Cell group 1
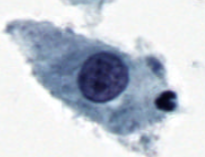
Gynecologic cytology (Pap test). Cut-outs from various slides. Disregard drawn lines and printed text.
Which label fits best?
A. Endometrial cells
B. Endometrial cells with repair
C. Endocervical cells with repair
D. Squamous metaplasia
D. Squamous metaplasia
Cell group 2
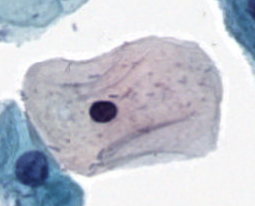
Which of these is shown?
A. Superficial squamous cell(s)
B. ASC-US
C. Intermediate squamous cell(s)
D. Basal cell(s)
A. Superficial squamous cell(s)
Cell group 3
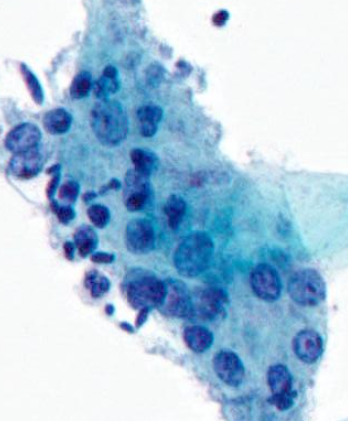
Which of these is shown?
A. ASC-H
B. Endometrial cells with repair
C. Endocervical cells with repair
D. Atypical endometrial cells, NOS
A. ASC-H